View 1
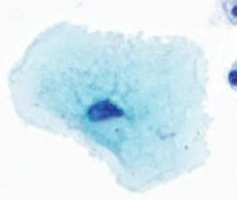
Pap test, light microscopy.
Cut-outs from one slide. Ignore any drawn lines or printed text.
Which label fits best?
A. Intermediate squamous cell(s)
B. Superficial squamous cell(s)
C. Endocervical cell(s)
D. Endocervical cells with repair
A. Intermediate squamous cell(s)
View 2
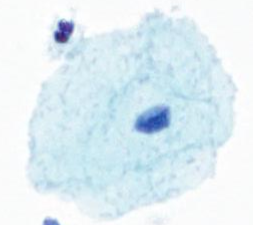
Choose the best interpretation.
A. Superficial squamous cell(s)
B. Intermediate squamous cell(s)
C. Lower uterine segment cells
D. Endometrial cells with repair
B. Intermediate squamous cell(s)
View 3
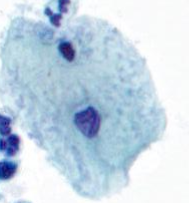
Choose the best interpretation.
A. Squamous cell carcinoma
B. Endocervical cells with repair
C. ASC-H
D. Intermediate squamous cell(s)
D. Intermediate squamous cell(s)